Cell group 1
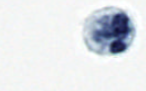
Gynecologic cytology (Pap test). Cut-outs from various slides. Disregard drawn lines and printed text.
Interpretation: neutrophil(s).
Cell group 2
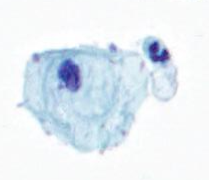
This shows intermediate squamous cell(s).
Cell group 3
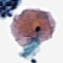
This shows superficial squamous cell(s).